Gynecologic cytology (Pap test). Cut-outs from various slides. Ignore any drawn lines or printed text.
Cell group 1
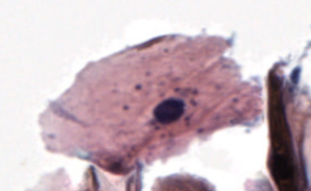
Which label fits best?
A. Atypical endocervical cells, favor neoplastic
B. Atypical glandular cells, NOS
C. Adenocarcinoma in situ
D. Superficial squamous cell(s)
D. Superficial squamous cell(s)
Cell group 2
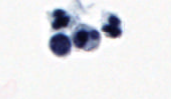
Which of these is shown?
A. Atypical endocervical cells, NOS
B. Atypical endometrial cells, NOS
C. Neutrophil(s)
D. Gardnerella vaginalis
C. Neutrophil(s)